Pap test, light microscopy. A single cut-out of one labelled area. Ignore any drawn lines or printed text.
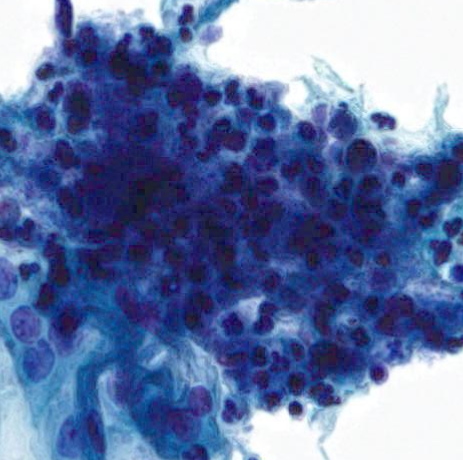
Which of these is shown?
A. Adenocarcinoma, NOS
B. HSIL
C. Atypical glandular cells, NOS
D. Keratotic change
B. HSIL